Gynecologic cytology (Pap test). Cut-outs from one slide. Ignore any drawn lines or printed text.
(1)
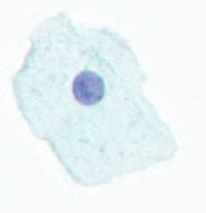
Interpretation: intermediate squamous cell(s).
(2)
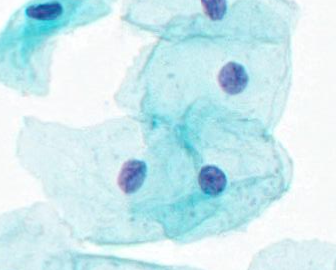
Intermediate squamous cell(s). Category: normal cellular component.
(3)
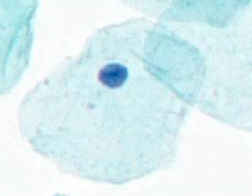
The finding here is intermediate squamous cell(s).
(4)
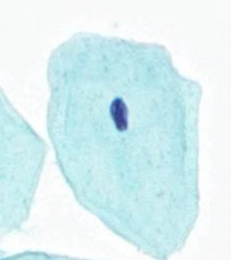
Superficial squamous cell(s).